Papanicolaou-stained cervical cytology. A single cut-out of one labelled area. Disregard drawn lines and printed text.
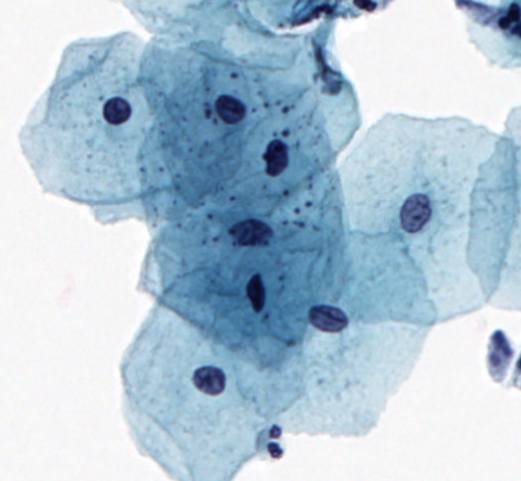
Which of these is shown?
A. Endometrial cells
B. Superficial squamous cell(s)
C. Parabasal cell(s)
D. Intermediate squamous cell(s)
D. Intermediate squamous cell(s)